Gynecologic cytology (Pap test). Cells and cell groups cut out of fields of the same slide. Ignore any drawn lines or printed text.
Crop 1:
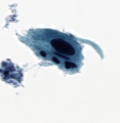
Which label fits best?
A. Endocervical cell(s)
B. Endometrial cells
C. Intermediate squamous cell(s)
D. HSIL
D. HSIL
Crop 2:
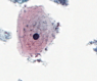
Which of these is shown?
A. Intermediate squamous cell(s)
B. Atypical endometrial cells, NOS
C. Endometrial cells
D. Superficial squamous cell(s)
D. Superficial squamous cell(s)
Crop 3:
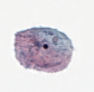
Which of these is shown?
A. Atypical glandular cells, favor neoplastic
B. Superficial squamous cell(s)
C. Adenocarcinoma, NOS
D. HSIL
B. Superficial squamous cell(s)